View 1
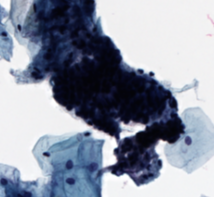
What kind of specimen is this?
Pap test, light microscopy.
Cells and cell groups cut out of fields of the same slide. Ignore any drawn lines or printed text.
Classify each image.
Read as endometrial cells.
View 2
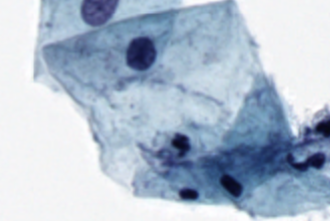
The finding here is intermediate squamous cell(s).
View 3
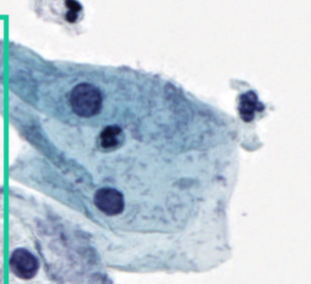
This shows intermediate squamous cell(s).
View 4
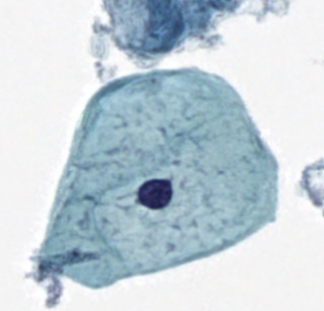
Intermediate squamous cell(s).
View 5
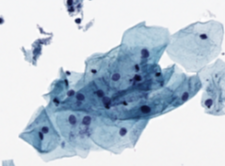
The finding here is intermediate squamous cell(s).
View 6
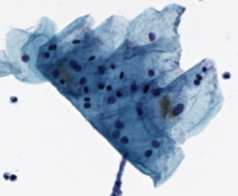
Intermediate squamous cell(s). Category: normal cellular component.
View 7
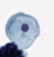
Read as squamous metaplasia.
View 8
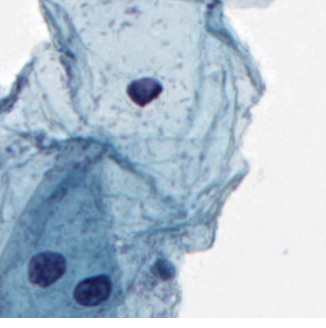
Interpretation: intermediate squamous cell(s).